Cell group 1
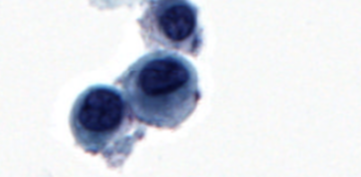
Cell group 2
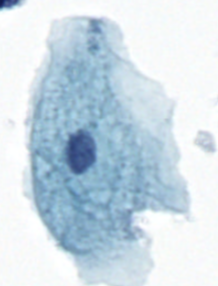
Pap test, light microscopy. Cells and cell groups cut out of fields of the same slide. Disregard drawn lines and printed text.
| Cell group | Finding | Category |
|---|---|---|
| 1 | ASC-H | epithelial cell abnormality, squamous |
| 2 | intermediate squamous cell(s) | normal cellular component |